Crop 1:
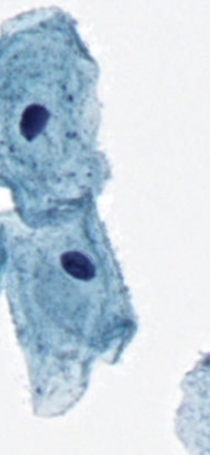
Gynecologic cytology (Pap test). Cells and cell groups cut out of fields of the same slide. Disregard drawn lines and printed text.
Intermediate squamous cell(s).
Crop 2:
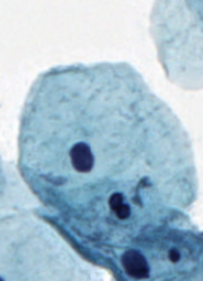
Intermediate squamous cell(s). Category: normal cellular component.
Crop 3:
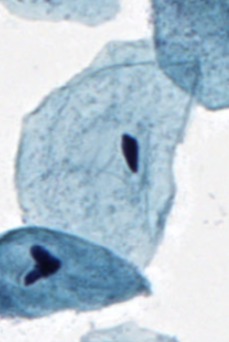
Superficial squamous cell(s). Category: normal cellular component.